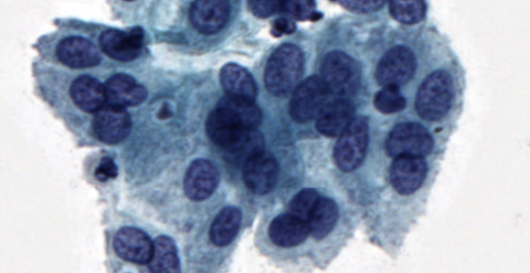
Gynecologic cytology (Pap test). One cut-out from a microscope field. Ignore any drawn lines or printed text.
Finding: ASC-H
Category: epithelial cell abnormality, squamous